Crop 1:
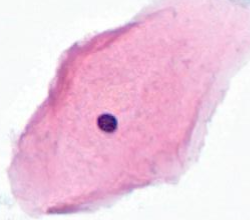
Pap test, light microscopy.
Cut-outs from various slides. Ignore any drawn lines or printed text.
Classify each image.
Superficial squamous cell(s).
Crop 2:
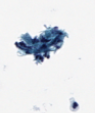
This shows polymorphonuclear neutrophil(s).
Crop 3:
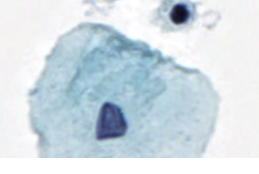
Intermediate squamous cell(s). Category: normal cellular component.